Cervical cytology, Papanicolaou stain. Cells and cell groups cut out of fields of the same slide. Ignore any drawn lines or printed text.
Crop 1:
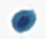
Finding: parabasal cell(s)
Category: normal cellular component
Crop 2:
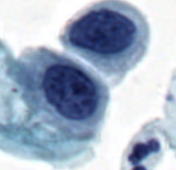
Finding: HSIL
Category: epithelial cell abnormality, squamous
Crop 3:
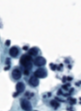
Finding: HSIL
Category: epithelial cell abnormality, squamous
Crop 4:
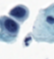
Finding: HSIL
Category: epithelial cell abnormality, squamous
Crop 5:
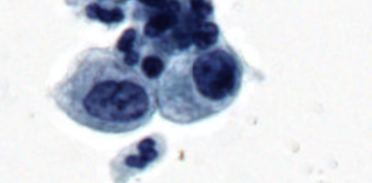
Finding: ASC-H
Category: epithelial cell abnormality, squamous
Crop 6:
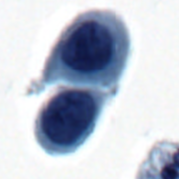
Finding: HSIL
Category: epithelial cell abnormality, squamous